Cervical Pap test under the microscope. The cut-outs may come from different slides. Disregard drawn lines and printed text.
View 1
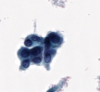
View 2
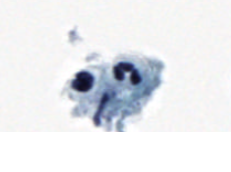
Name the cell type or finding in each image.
View 1: HSIL
View 2: polymorphonuclear neutrophil(s)